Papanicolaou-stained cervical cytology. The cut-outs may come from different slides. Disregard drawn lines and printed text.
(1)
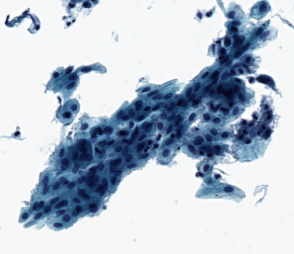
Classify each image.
Parabasal cell(s). Category: normal cellular component.
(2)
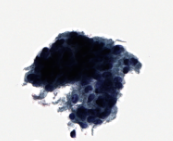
This shows HSIL.
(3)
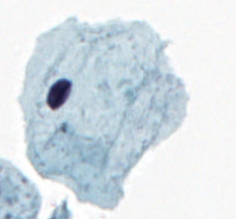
Superficial squamous cell(s). Category: normal cellular component.
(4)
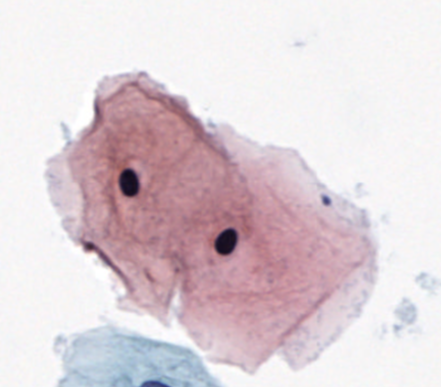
Interpretation: superficial squamous cell(s).
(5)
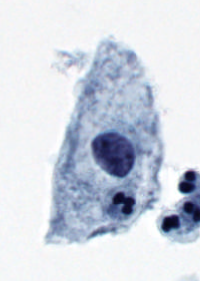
Seen here: intermediate squamous cell(s) (category: normal cellular component).
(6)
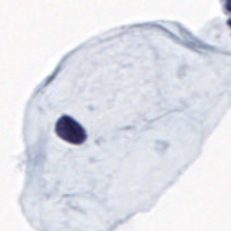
Read as superficial squamous cell(s).
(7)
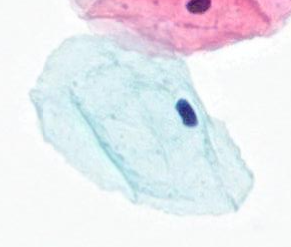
Superficial squamous cell(s).
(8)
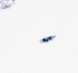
This shows neutrophil(s).